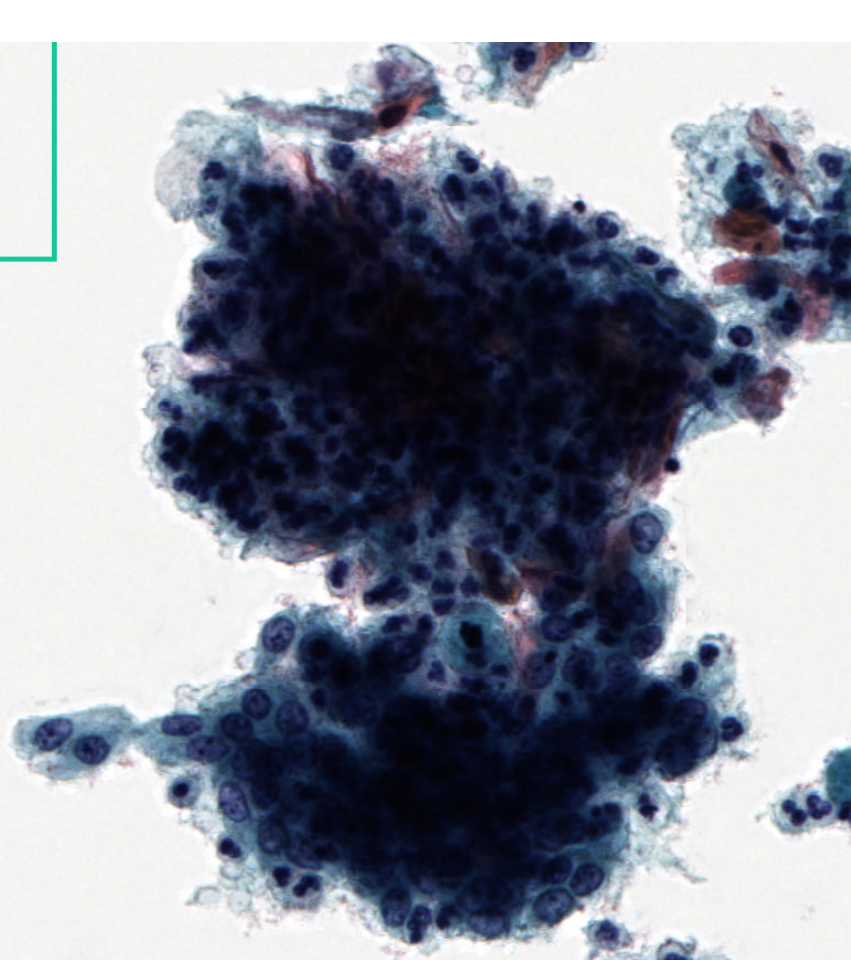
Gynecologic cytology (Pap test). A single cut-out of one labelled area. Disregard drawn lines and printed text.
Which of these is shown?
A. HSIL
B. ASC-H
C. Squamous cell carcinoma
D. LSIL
C. Squamous cell carcinoma